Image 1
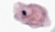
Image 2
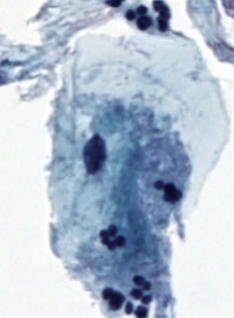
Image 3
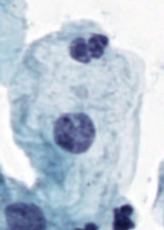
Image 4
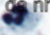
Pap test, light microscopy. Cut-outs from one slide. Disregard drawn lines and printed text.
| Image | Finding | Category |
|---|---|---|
| 1 | superficial squamous cell(s) | normal cellular component |
| 2 | intermediate squamous cell(s) | normal cellular component |
| 3 | intermediate squamous cell(s) | normal cellular component |
| 4 | polymorphonuclear neutrophil(s) | - |